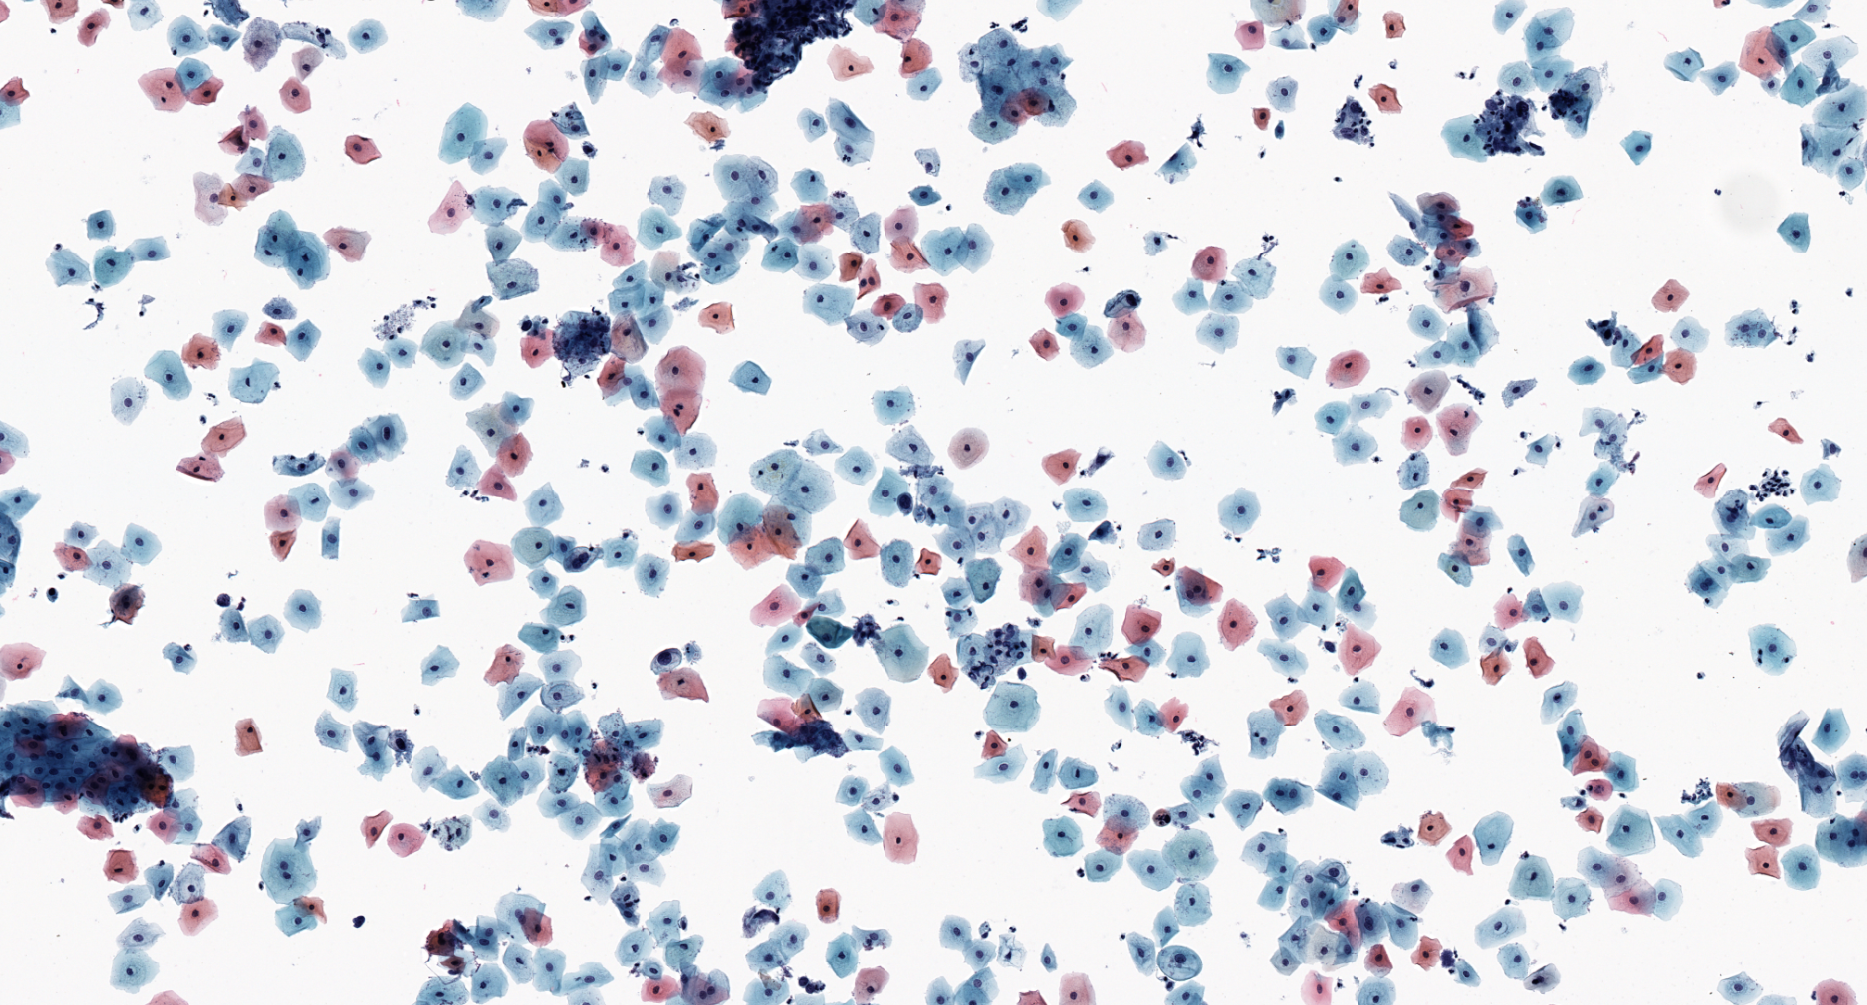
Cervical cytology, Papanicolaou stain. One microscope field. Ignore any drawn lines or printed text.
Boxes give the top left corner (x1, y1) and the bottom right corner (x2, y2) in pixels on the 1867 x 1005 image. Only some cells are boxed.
Endocervical cell(s) at x1=1571, y1=300, x2=1630, y2=350